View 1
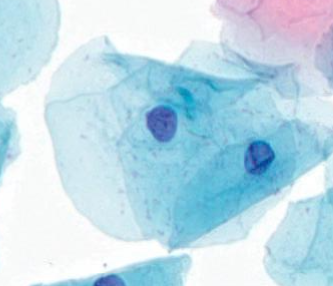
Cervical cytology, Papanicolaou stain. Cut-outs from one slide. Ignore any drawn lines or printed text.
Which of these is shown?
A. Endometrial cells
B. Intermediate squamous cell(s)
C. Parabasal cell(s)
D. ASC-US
B. Intermediate squamous cell(s)
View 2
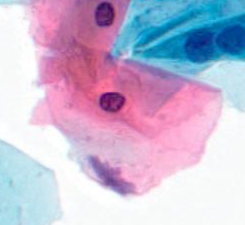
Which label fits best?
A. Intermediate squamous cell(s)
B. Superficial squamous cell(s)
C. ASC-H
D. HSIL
B. Superficial squamous cell(s)